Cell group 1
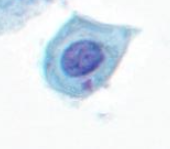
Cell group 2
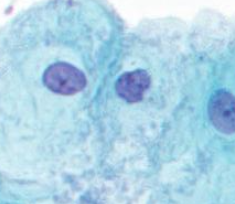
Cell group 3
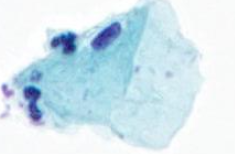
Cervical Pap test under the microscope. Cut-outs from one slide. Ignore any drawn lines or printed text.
Cell group 1: ASC-H
Cell group 2: Gardnerella vaginalis
Cell group 3: superficial squamous cell(s)